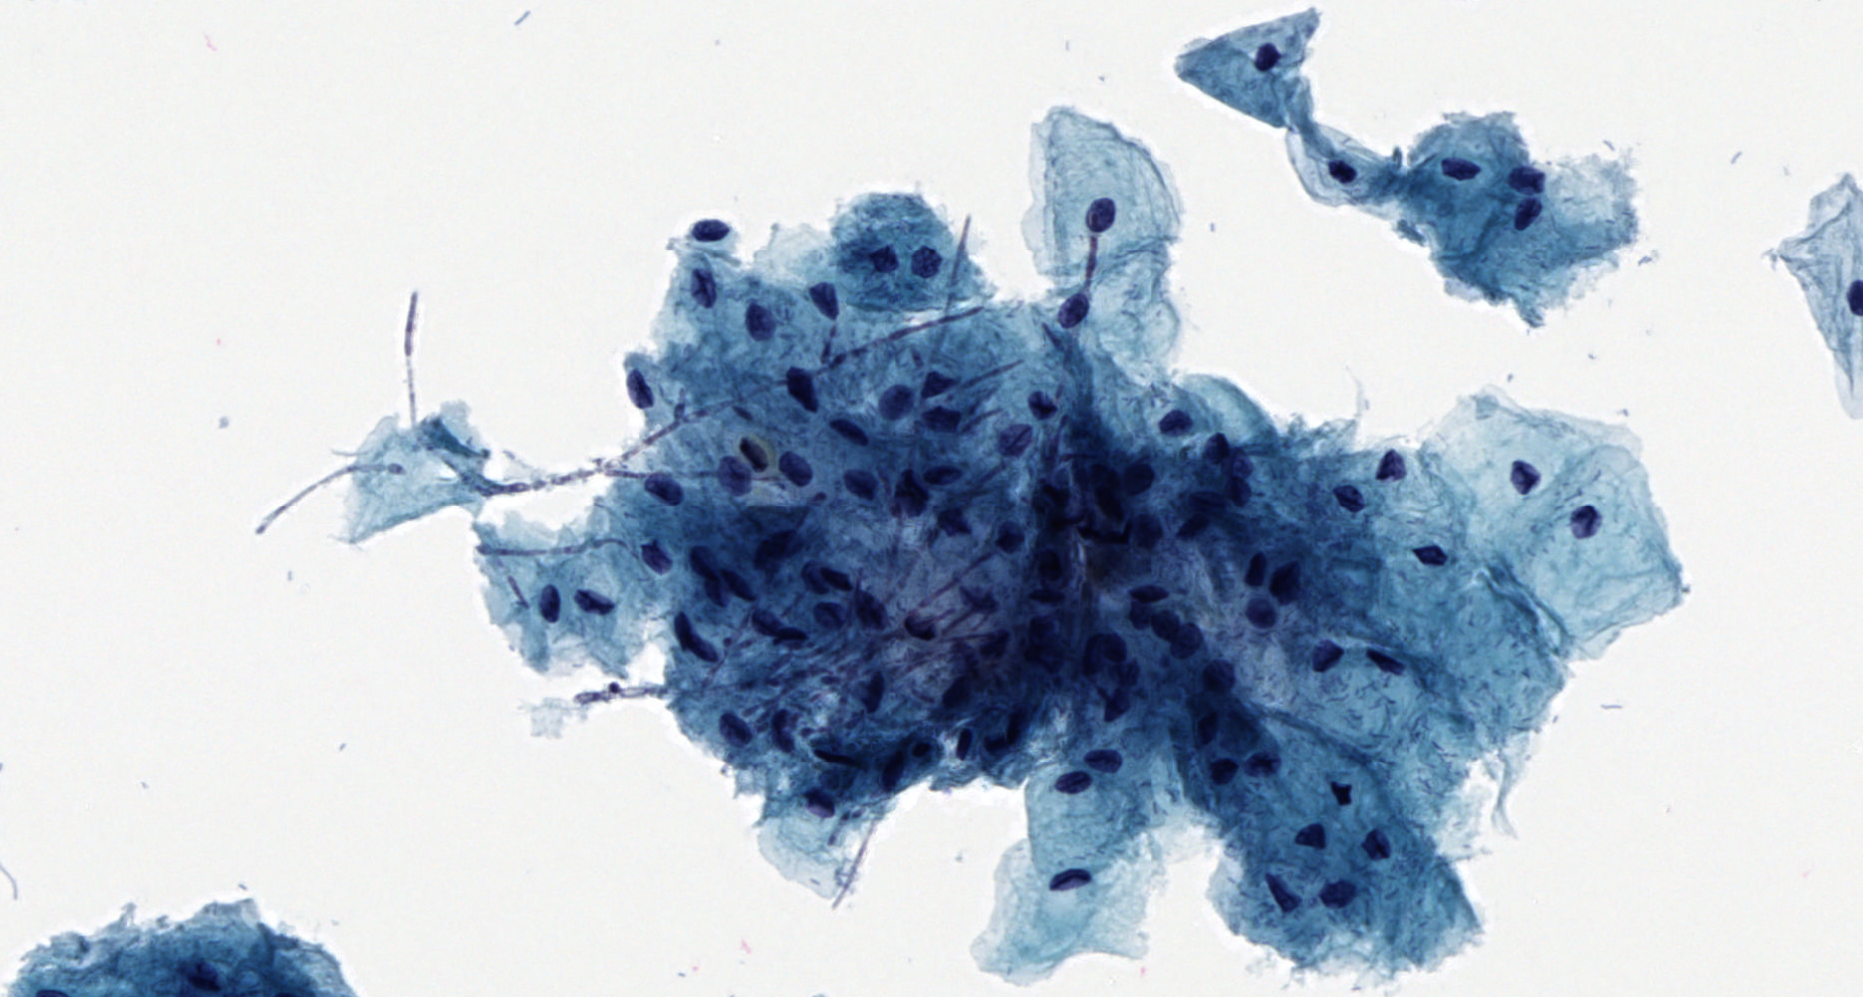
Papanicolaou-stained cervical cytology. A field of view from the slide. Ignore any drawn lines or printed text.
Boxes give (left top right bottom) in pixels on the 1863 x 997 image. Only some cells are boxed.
1. Fungal organisms morphologically consistent with Candida spp.: (170 98 1198 917)